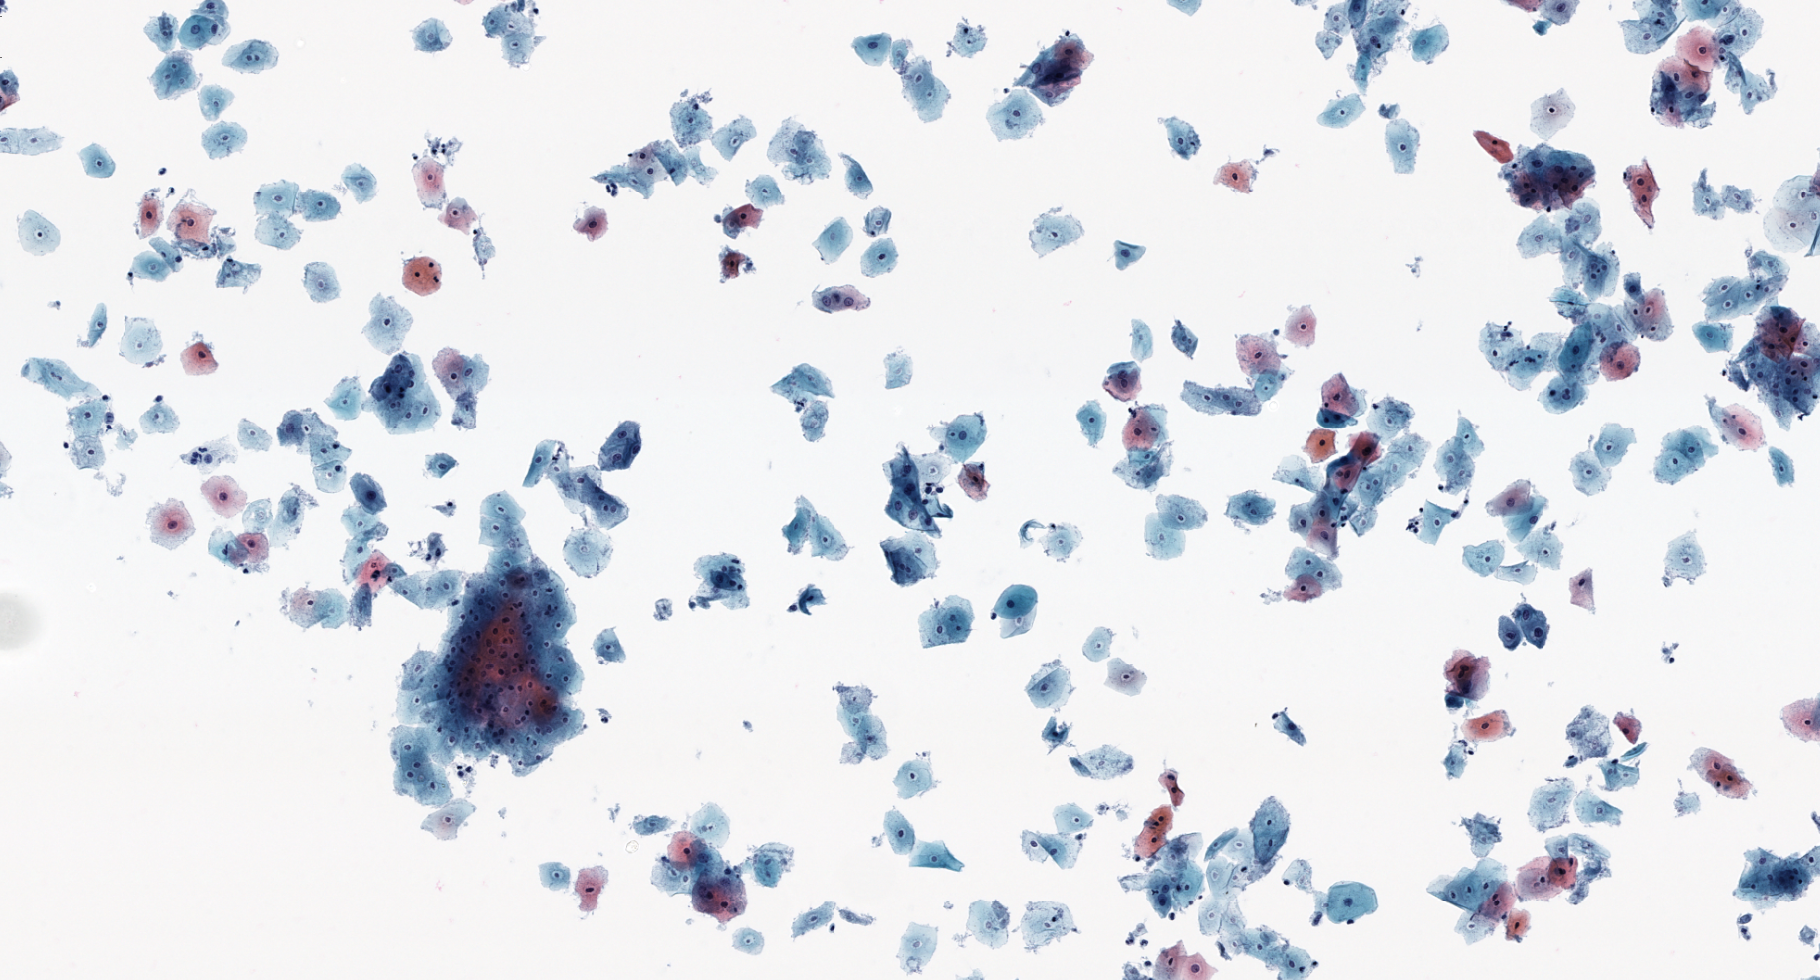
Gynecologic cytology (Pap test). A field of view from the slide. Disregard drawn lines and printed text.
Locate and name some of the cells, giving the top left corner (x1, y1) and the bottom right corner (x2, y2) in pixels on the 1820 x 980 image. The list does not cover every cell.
Squamous cell(s) with a perinuclear halo at x1=453, y1=0, x2=572, y2=81
Squamous cell(s) with a perinuclear halo at x1=688, y1=105, x2=774, y2=168
Squamous cell(s) with a perinuclear halo at x1=1066, y1=631, x2=1182, y2=717